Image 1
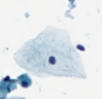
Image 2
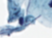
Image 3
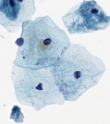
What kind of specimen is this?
Cervical Pap test under the microscope.
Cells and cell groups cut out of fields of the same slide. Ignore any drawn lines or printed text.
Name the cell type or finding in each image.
Image 1: intermediate squamous cell(s)
Image 2: Candida spp.
Image 3: superficial squamous cell(s)